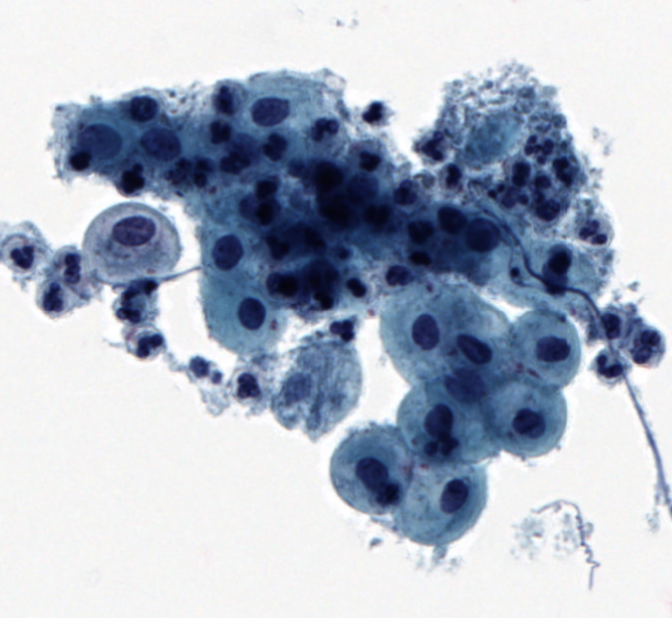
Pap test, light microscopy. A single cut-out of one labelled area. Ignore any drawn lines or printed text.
Seen here: squamous metaplasia (category: non-neoplastic finding).